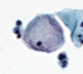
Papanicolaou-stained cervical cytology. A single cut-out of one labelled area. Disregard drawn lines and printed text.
Seen here: shift in flora suggestive of bacterial vaginosis (category: organism).